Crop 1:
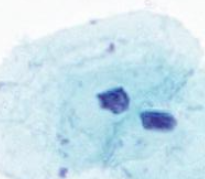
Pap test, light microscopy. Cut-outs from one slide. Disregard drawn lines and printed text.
Finding: superficial squamous cell(s)
Category: normal cellular component
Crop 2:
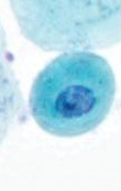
Finding: squamous metaplasia
Category: non-neoplastic finding
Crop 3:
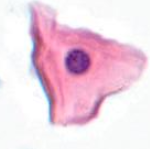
Finding: superficial squamous cell(s)
Category: normal cellular component
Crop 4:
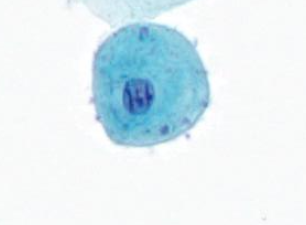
Finding: squamous metaplasia
Category: non-neoplastic finding
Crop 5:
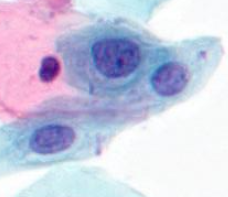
Finding: squamous metaplasia
Category: non-neoplastic finding
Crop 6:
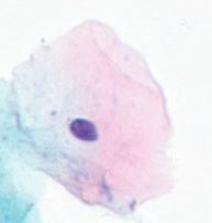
Finding: superficial squamous cell(s)
Category: normal cellular component